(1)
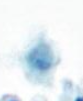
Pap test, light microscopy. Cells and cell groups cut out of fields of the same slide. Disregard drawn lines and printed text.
Trichomonas vaginalis. Category: organism.
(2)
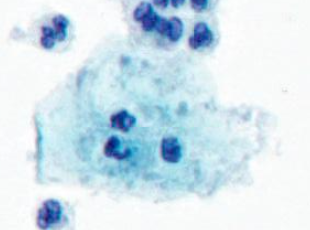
Interpretation: superficial squamous cell(s).
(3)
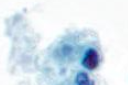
Trichomonas vaginalis.
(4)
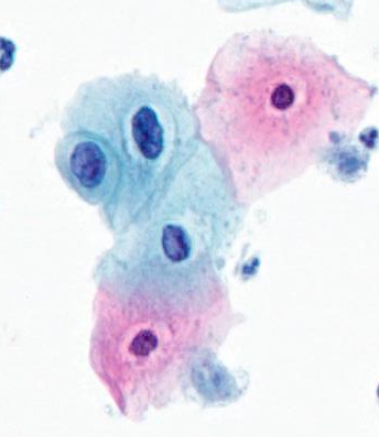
The finding here is low-grade squamous intraepithelial lesion (LSIL).
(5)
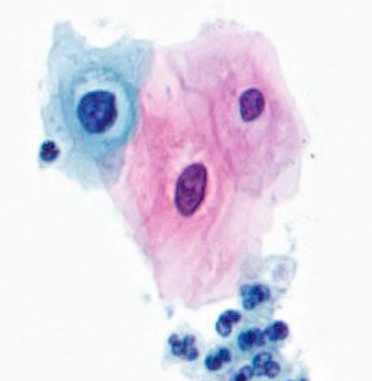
Low-grade squamous intraepithelial lesion (LSIL).
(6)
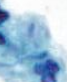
Seen here: Trichomonas vaginalis (category: organism).
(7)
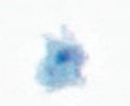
The finding here is Trichomonas vaginalis.
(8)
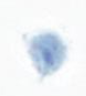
This shows Trichomonas vaginalis.